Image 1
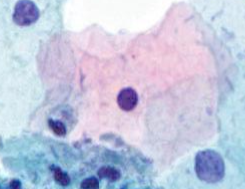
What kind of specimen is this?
Papanicolaou-stained cervical cytology.
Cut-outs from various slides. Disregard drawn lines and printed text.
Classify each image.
This shows superficial squamous cell(s).
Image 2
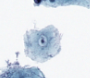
Squamous cell(s) with a perinuclear halo.
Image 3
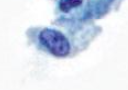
This shows histiocyte(s).
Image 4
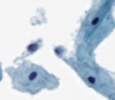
Interpretation: Trichomonas vaginalis.